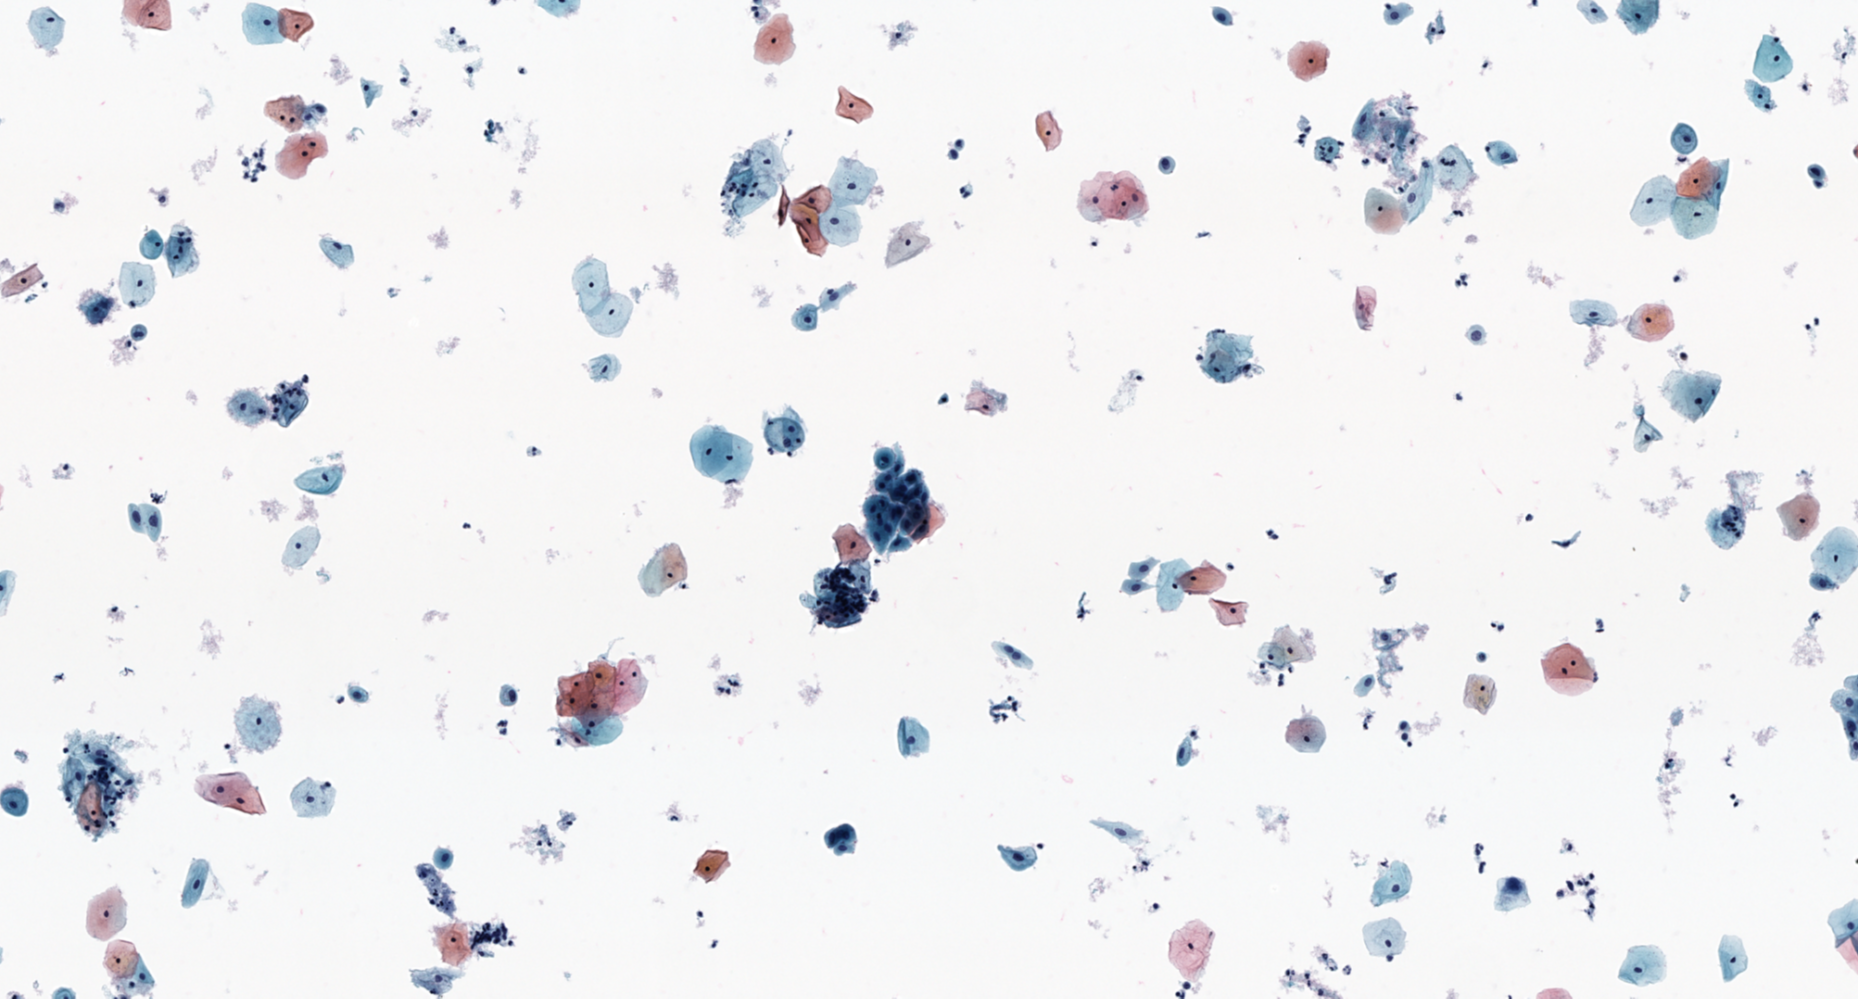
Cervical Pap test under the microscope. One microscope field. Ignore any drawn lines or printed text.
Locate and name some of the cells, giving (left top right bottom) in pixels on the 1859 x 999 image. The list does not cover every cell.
Superficial squamous cell(s) at (501 223 729 394)
Parabasal cell(s) at (823 419 977 564)